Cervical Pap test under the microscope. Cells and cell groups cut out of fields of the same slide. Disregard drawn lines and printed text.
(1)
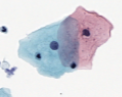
Read as superficial squamous cell(s).
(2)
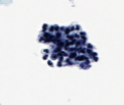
This shows polymorphonuclear neutrophil(s).
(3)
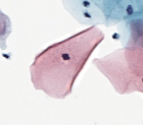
Superficial squamous cell(s).
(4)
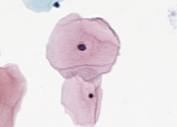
Superficial squamous cell(s).
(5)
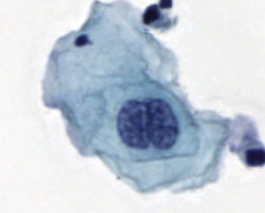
LSIL.